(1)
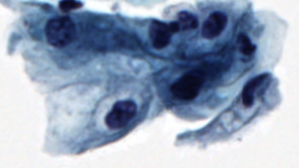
Gynecologic cytology (Pap test).
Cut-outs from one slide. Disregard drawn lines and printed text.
This shows squamous cell(s) with repair.
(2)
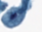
Squamous metaplasia. Category: non-neoplastic finding.
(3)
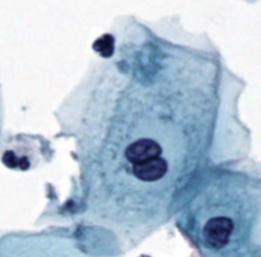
Interpretation: intermediate squamous cell(s).
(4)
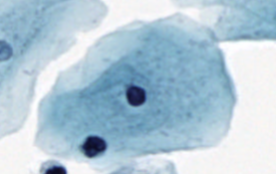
This shows intermediate squamous cell(s).
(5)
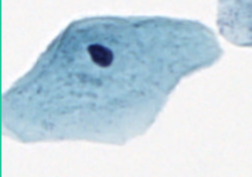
Read as intermediate squamous cell(s).
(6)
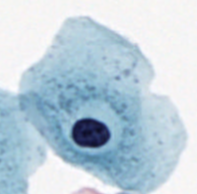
The finding here is atypical squamous cells of undetermined significance (ASC-US).